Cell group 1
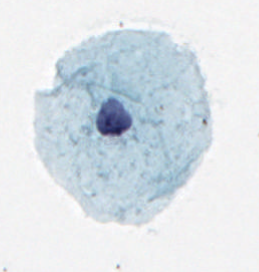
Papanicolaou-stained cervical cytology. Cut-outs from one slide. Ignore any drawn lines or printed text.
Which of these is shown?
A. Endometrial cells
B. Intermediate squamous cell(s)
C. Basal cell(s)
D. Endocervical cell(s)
B. Intermediate squamous cell(s)
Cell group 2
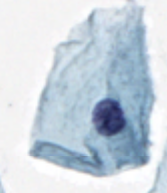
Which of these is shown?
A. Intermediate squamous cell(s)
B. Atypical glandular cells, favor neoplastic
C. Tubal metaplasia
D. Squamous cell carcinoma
A. Intermediate squamous cell(s)
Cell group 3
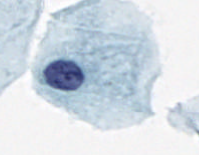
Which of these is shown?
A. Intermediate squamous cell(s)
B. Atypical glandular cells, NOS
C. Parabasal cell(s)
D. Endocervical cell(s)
A. Intermediate squamous cell(s)